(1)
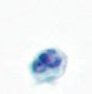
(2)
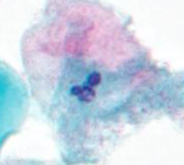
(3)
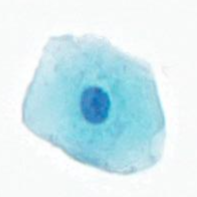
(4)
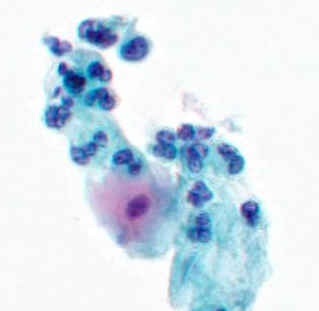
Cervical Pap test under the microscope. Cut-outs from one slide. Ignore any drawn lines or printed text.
Image 1: polymorphonuclear neutrophil(s)
Image 2: intermediate squamous cell(s)
Image 3: intermediate squamous cell(s)
Image 4: polymorphonuclear neutrophil(s)